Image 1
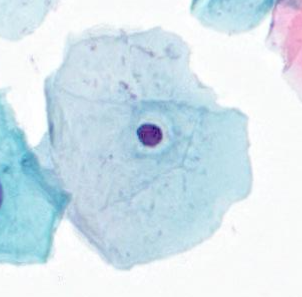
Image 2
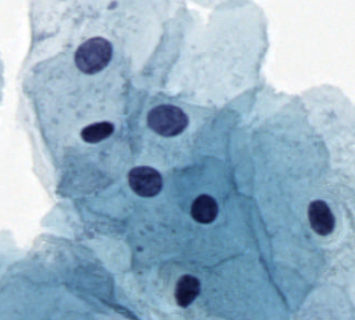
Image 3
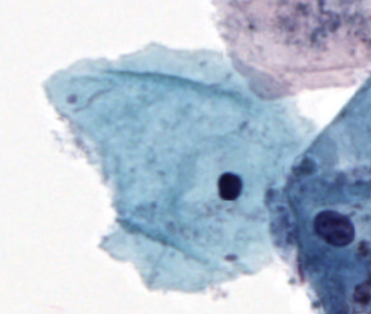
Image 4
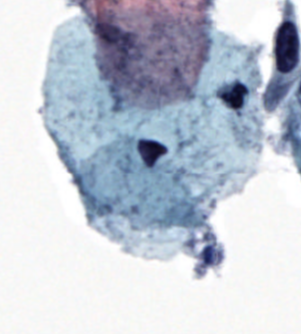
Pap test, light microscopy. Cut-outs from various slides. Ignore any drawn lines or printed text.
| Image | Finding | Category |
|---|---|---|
| 1 | superficial squamous cell(s) | normal cellular component |
| 2 | intermediate squamous cell(s) | normal cellular component |
| 3 | superficial squamous cell(s) | normal cellular component |
| 4 | superficial squamous cell(s) | normal cellular component |